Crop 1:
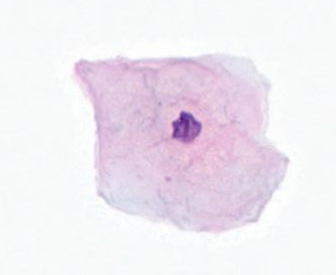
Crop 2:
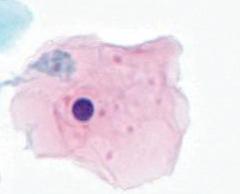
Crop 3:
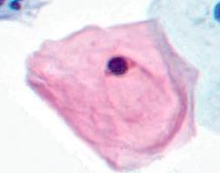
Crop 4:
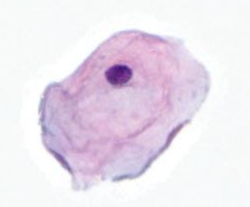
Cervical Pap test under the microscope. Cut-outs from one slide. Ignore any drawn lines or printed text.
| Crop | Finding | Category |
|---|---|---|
| 1 | intermediate squamous cell(s) | normal cellular component |
| 2 | superficial squamous cell(s) | normal cellular component |
| 3 | superficial squamous cell(s) | normal cellular component |
| 4 | superficial squamous cell(s) | normal cellular component |